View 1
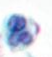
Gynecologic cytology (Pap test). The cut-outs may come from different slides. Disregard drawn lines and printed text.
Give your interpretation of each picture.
Read as neutrophil(s).
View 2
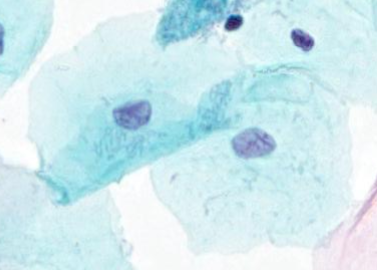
The finding here is intermediate squamous cell(s).
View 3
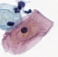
Interpretation: superficial squamous cell(s).
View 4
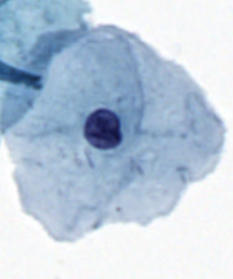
Interpretation: intermediate squamous cell(s).